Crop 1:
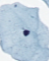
Papanicolaou-stained cervical cytology.
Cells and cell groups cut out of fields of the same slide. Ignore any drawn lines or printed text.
Superficial squamous cell(s). Category: normal cellular component.
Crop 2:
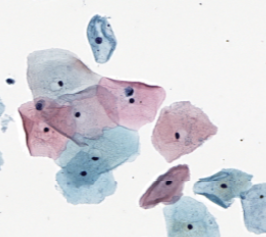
Superficial squamous cell(s). Category: normal cellular component.
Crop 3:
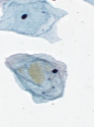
Read as superficial squamous cell(s).
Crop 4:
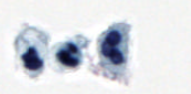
Polymorphonuclear neutrophil(s).
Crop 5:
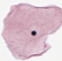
Read as superficial squamous cell(s).
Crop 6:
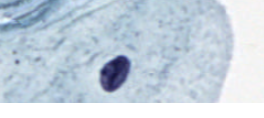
Intermediate squamous cell(s).